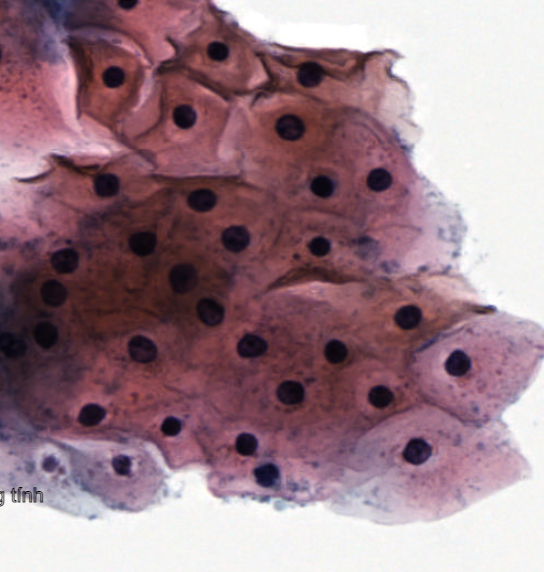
Gynecologic cytology (Pap test).
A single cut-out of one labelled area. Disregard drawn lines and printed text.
Finding: keratotic change
Category: non-neoplastic finding